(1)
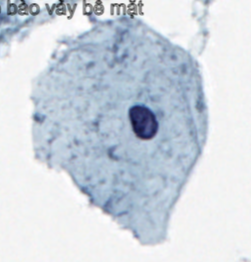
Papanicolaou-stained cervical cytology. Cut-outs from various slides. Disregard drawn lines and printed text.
Finding: superficial squamous cell(s)
Category: normal cellular component
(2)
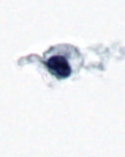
Finding: neutrophil(s)